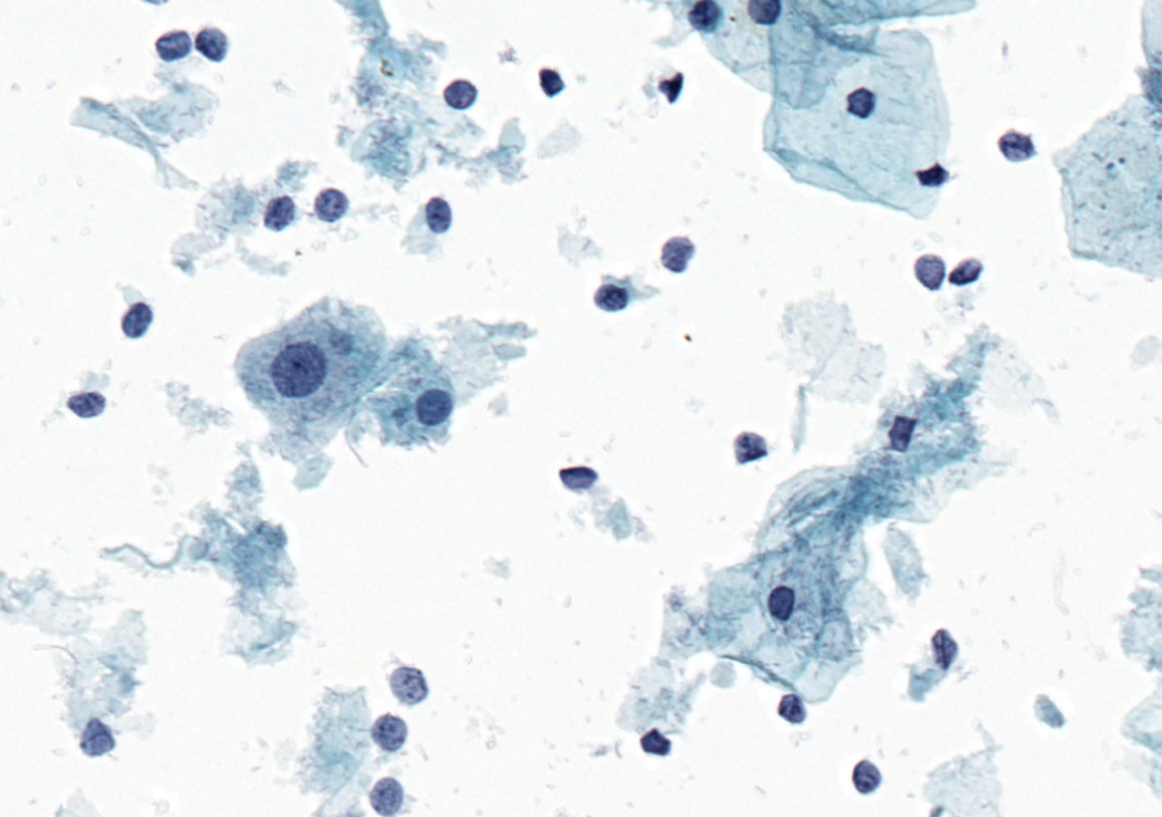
Papanicolaou-stained cervical cytology.
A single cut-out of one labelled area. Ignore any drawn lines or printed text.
{"finding": "Gardnerella vaginalis", "category": "organism"}